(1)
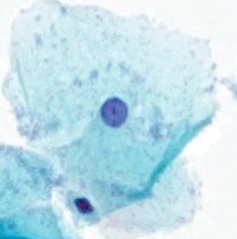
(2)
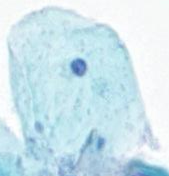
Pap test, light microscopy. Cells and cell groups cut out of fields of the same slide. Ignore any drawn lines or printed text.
Image 1: intermediate squamous cell(s)
Image 2: superficial squamous cell(s)